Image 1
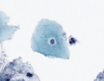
Gynecologic cytology (Pap test).
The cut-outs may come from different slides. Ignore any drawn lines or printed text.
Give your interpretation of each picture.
The finding here is squamous cell(s) with a perinuclear halo.
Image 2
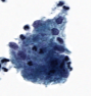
Interpretation: squamous metaplasia.
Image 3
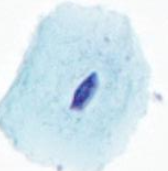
This shows superficial squamous cell(s).
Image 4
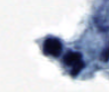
Read as polymorphonuclear neutrophil(s).
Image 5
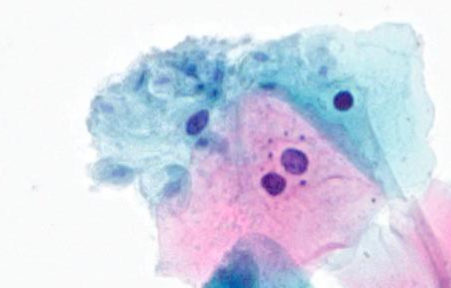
Interpretation: Trichomonas vaginalis.
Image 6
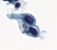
This shows low-grade squamous intraepithelial lesion (LSIL).
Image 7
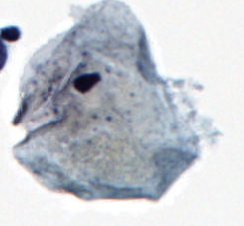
Superficial squamous cell(s).
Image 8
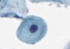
The finding here is squamous metaplasia.